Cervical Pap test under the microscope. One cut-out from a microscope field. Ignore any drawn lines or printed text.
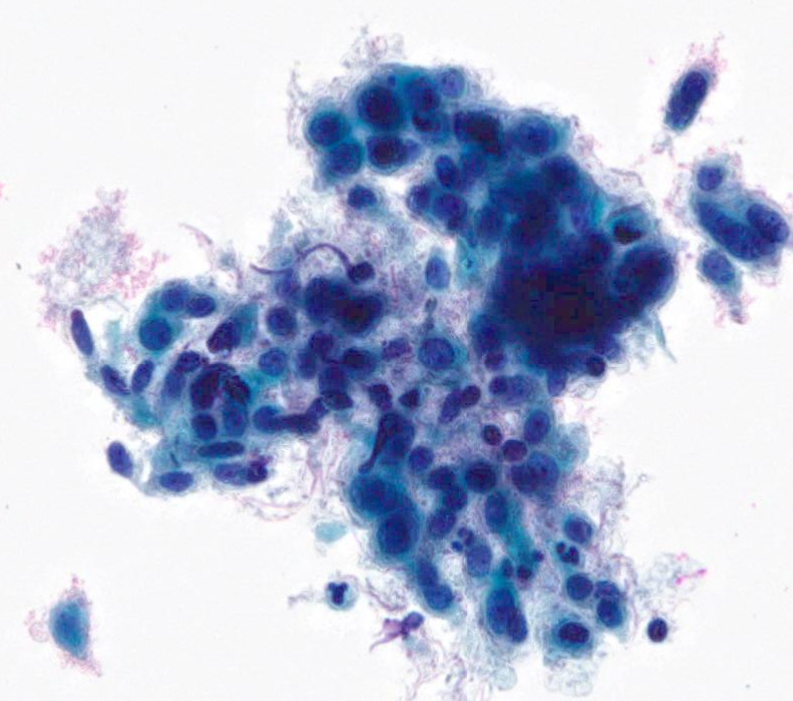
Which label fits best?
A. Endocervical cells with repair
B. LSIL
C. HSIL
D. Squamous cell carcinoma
C. HSIL